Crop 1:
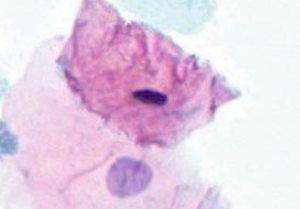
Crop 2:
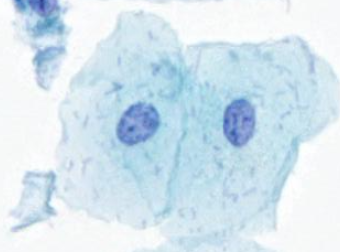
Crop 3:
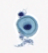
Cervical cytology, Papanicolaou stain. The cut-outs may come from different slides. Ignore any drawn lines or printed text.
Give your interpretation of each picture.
Crop 1: low-grade squamous intraepithelial lesion (LSIL)
Crop 2: intermediate squamous cell(s)
Crop 3: parabasal cell(s)